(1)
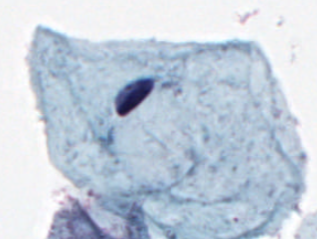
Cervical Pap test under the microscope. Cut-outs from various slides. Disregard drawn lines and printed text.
The finding here is intermediate squamous cell(s).
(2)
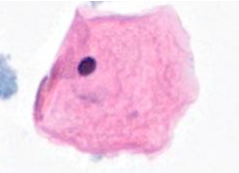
Interpretation: superficial squamous cell(s).